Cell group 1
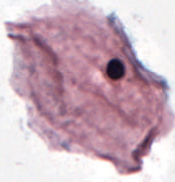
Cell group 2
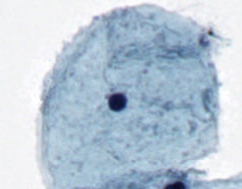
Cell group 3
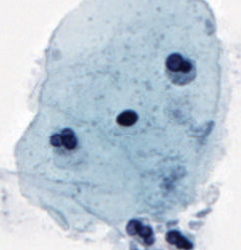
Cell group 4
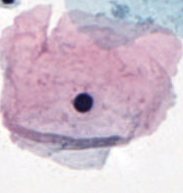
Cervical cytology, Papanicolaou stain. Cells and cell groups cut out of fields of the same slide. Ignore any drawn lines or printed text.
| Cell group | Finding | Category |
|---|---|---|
| 1 | superficial squamous cell(s) | normal cellular component |
| 2 | superficial squamous cell(s) | normal cellular component |
| 3 | superficial squamous cell(s) | normal cellular component |
| 4 | superficial squamous cell(s) | normal cellular component |